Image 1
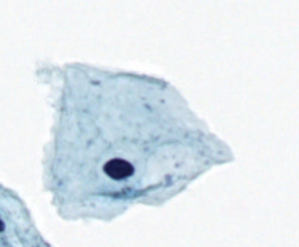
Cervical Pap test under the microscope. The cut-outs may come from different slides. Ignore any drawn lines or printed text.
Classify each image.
This shows intermediate squamous cell(s).
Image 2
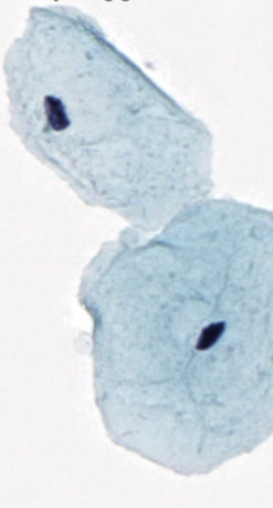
Read as superficial squamous cell(s).